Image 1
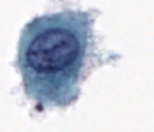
Gynecologic cytology (Pap test).
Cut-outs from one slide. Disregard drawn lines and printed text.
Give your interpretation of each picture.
Interpretation: parabasal cell(s).
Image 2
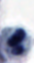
Neutrophil(s).
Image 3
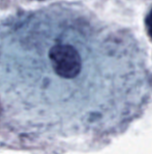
Intermediate squamous cell(s). Category: normal cellular component.
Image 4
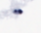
Read as neutrophil(s).
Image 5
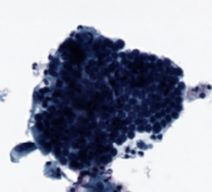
Interpretation: endocervical cell(s).
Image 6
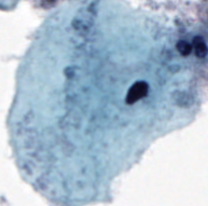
Interpretation: superficial squamous cell(s).
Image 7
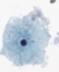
The finding here is superficial squamous cell(s).
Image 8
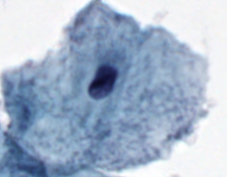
Intermediate squamous cell(s).